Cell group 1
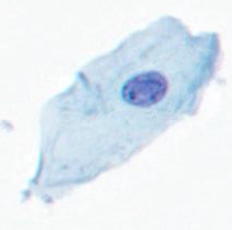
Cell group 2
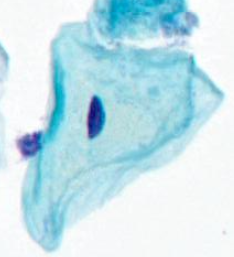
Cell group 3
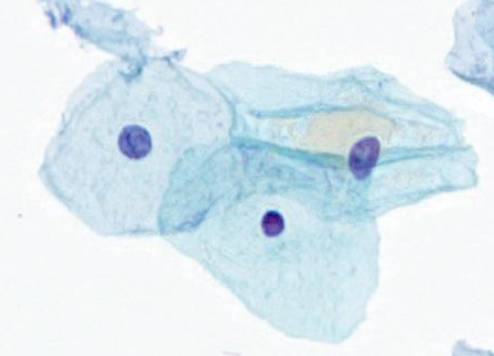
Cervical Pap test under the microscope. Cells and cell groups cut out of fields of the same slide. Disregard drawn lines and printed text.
{"cell_group_1": "ASC-US", "cell_group_2": "superficial squamous cell(s)", "cell_group_3": "intermediate squamous cell(s)"}